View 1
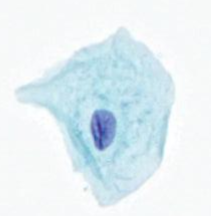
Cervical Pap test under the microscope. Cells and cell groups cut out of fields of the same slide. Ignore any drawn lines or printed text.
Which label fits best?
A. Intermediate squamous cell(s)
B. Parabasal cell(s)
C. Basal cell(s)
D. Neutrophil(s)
A. Intermediate squamous cell(s)
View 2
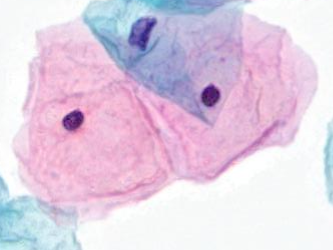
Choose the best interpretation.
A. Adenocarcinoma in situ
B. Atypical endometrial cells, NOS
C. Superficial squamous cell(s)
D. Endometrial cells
C. Superficial squamous cell(s)
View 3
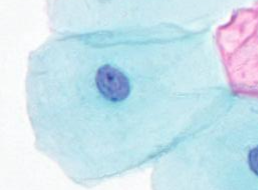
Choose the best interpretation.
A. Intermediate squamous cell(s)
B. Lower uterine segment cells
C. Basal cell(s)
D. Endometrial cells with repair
A. Intermediate squamous cell(s)